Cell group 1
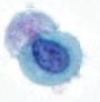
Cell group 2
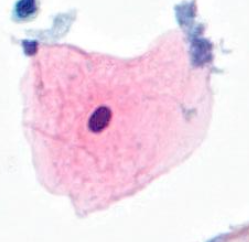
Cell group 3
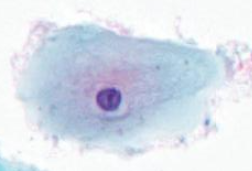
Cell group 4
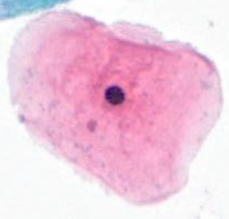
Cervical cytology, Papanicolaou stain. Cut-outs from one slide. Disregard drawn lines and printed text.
Cell group 1: parabasal cell(s)
Cell group 2: superficial squamous cell(s)
Cell group 3: basal cell(s)
Cell group 4: superficial squamous cell(s)